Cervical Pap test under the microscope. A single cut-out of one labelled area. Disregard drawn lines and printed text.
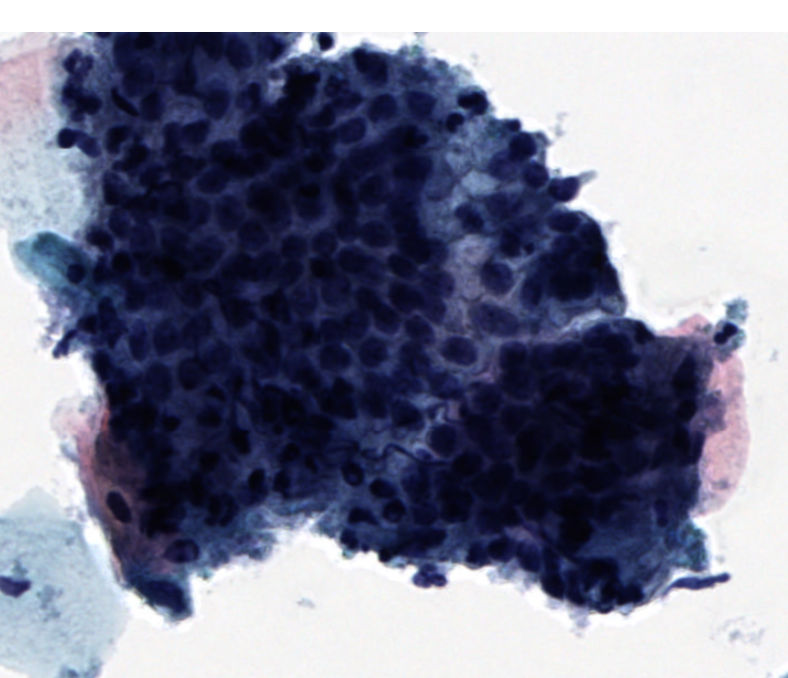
This shows endocervical glandular cell(s).